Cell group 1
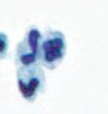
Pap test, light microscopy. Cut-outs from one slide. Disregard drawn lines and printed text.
Finding: neutrophil(s)
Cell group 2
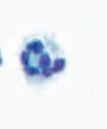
Finding: neutrophil(s)